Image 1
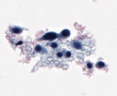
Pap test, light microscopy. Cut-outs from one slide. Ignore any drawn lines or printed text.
Finding: HSIL
Category: epithelial cell abnormality, squamous
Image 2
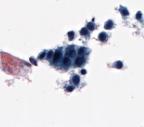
Finding: ASC-H
Category: epithelial cell abnormality, squamous
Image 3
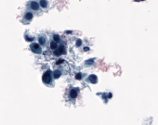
Finding: squamous cell carcinoma (SCC)
Category: epithelial cell abnormality, squamous